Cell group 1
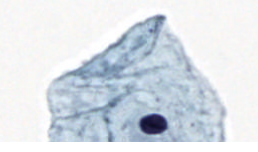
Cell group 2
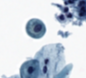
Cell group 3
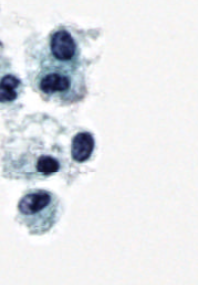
Gynecologic cytology (Pap test).
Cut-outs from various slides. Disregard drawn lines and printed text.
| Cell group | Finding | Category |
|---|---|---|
| 1 | superficial squamous cell(s) | normal cellular component |
| 2 | squamous metaplasia | non-neoplastic finding |
| 3 | histiocyte(s) | - |